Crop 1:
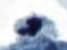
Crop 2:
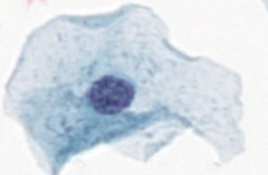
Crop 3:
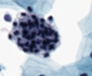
Gynecologic cytology (Pap test).
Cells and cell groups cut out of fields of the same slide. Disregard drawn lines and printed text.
Crop 1: polymorphonuclear neutrophil(s)
Crop 2: intermediate squamous cell(s)
Crop 3: polymorphonuclear neutrophil(s)